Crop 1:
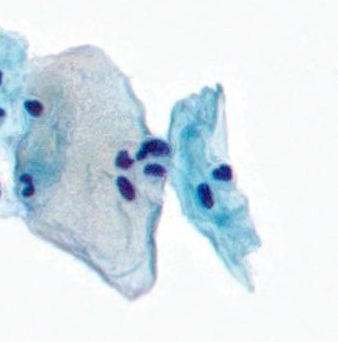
Papanicolaou-stained cervical cytology.
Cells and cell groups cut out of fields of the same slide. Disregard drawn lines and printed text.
Seen here: superficial squamous cell(s) (category: normal cellular component).
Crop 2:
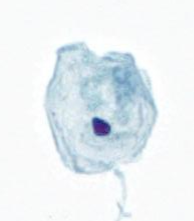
Read as superficial squamous cell(s).
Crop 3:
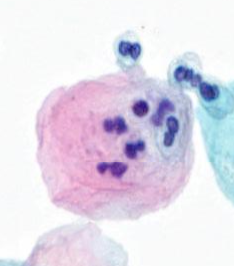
Interpretation: superficial squamous cell(s).
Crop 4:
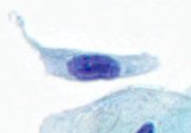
HSIL. Category: epithelial cell abnormality, squamous.
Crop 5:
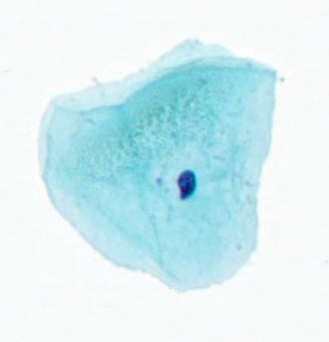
Interpretation: superficial squamous cell(s).
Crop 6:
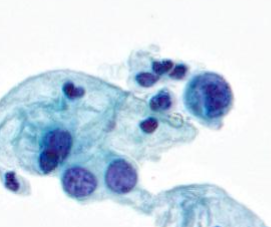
The finding here is HSIL.
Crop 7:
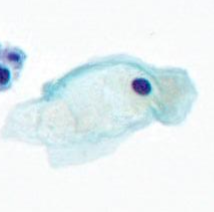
Seen here: superficial squamous cell(s) (category: normal cellular component).
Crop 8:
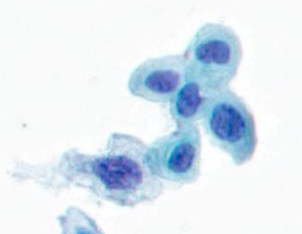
This shows HSIL.